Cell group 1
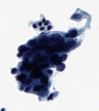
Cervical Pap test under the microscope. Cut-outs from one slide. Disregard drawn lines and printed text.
The finding here is HSIL.
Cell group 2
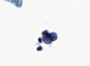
Read as HSIL.
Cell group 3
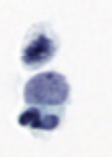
The finding here is neutrophil(s).
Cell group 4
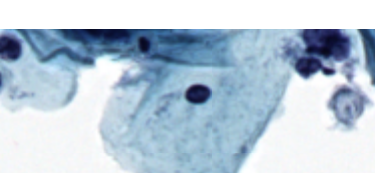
Intermediate squamous cell(s). Category: normal cellular component.
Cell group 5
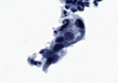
Read as HSIL.
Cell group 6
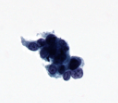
HSIL. Category: epithelial cell abnormality, squamous.
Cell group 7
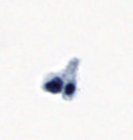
This shows neutrophil(s).
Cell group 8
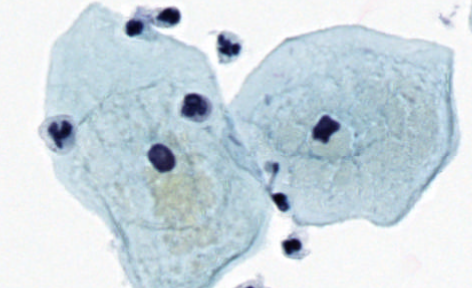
Interpretation: intermediate squamous cell(s).